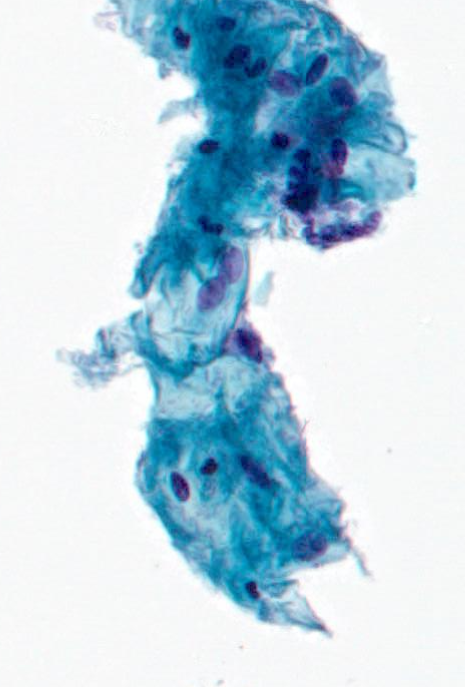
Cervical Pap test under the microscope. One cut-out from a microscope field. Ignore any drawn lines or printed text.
Finding: intermediate squamous cell(s)
Category: normal cellular component